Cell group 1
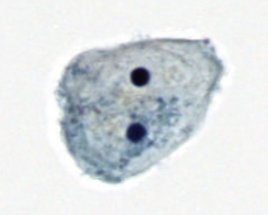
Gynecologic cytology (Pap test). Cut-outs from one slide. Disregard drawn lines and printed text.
Finding: superficial squamous cell(s)
Category: normal cellular component
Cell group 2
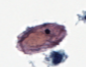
Finding: superficial squamous cell(s)
Category: normal cellular component
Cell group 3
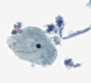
Finding: intermediate squamous cell(s)
Category: normal cellular component
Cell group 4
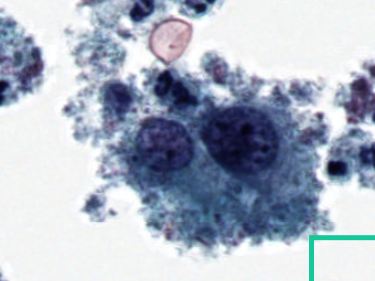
Finding: high-grade squamous intraepithelial lesion (HSIL)
Category: epithelial cell abnormality, squamous
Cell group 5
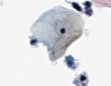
Finding: superficial squamous cell(s)
Category: normal cellular component